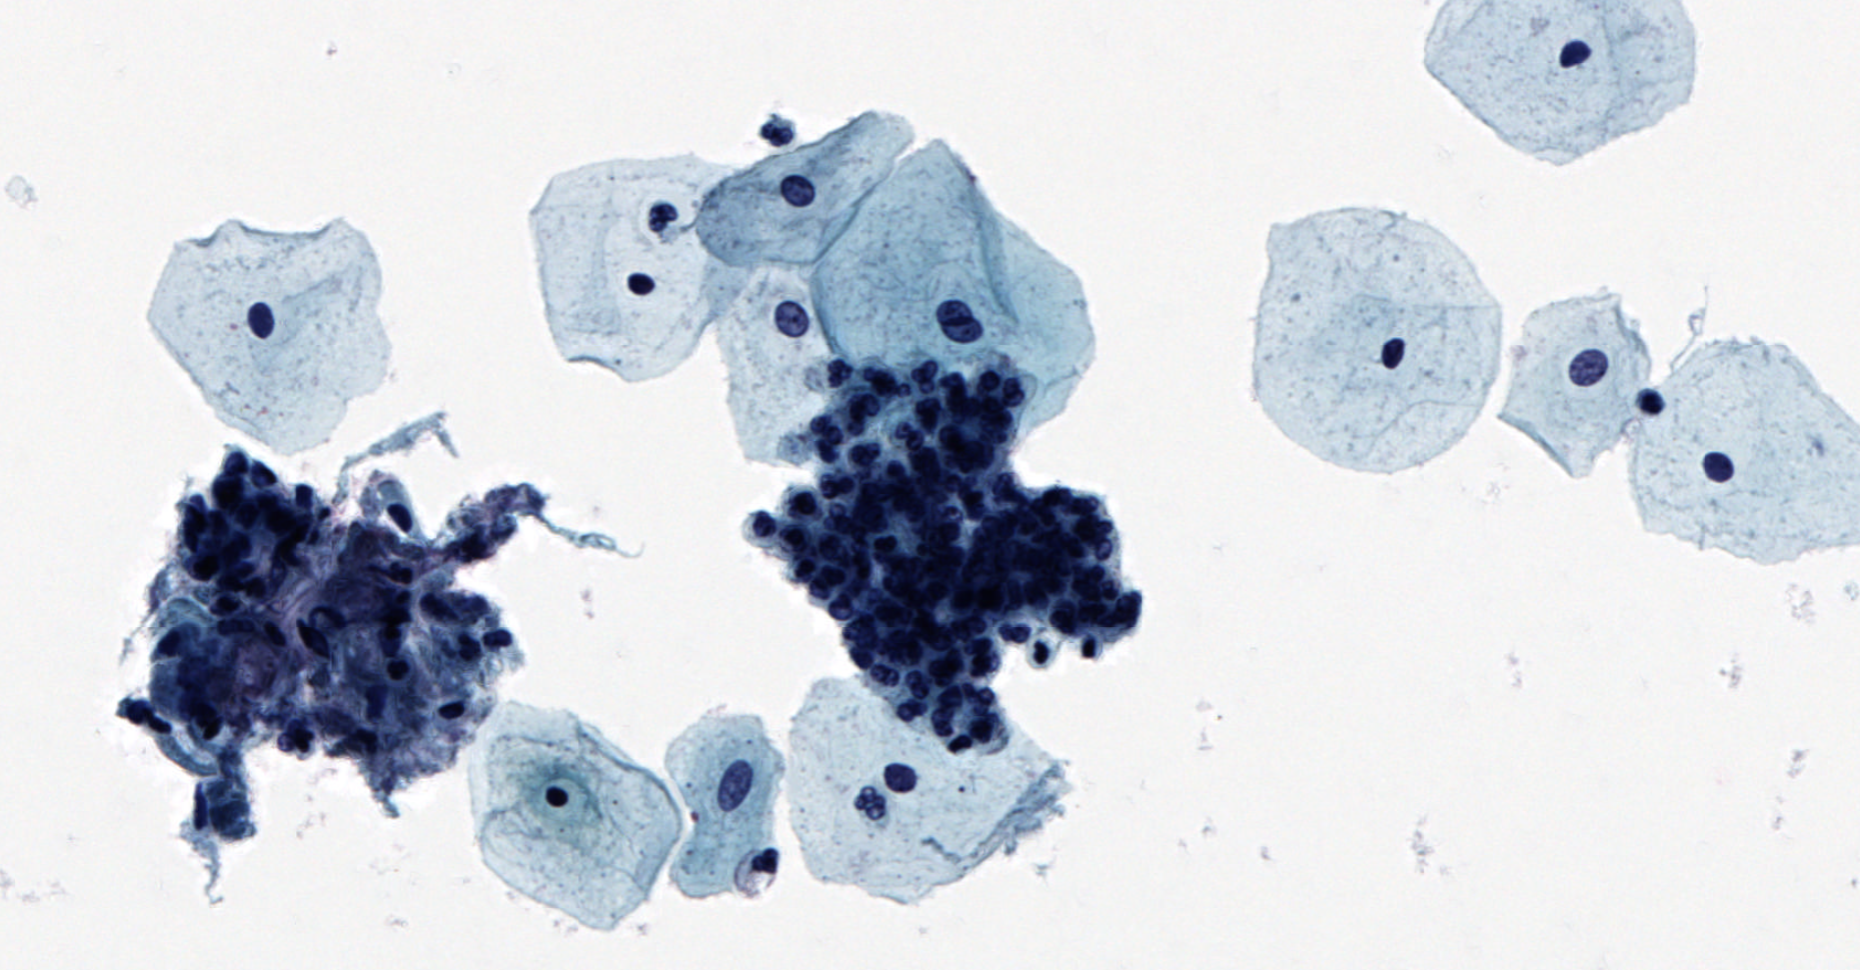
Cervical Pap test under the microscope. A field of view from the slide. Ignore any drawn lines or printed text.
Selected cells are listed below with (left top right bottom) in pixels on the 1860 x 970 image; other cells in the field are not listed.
- (135 206 430 440): intermediate squamous cell(s)
- (435 689 671 941): superficial squamous cell(s)
- (518 95 1167 501): intermediate squamous cell(s)
- (668 681 1209 970): intermediate squamous cell(s)
- (1259 215 1532 506): superficial squamous cell(s)
- (1399 0 1742 189): superficial squamous cell(s)